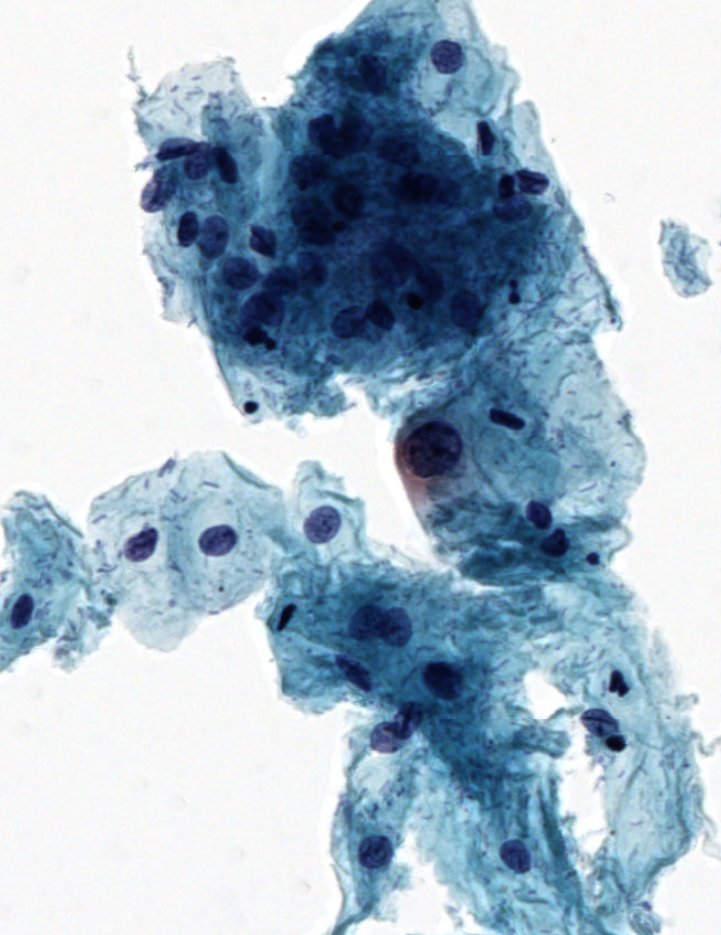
Gynecologic cytology (Pap test).
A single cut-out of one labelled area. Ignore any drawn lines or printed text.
{"finding": "LSIL", "category": "epithelial cell abnormality, squamous"}